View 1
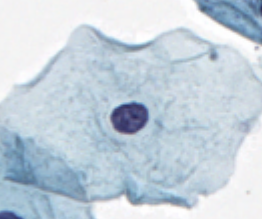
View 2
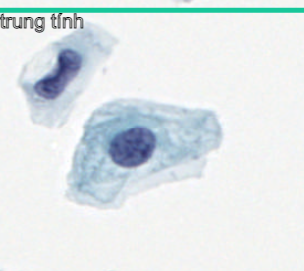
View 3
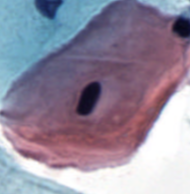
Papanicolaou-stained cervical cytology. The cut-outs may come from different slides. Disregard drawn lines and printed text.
View 1: intermediate squamous cell(s)
View 2: intermediate squamous cell(s)
View 3: superficial squamous cell(s)